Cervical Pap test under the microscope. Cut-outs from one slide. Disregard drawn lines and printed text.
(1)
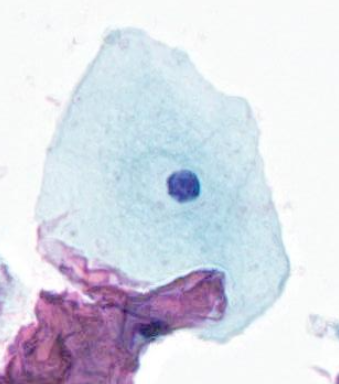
This shows intermediate squamous cell(s).
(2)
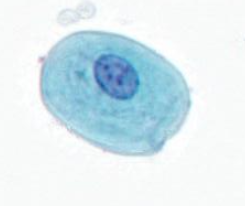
Read as squamous metaplasia.
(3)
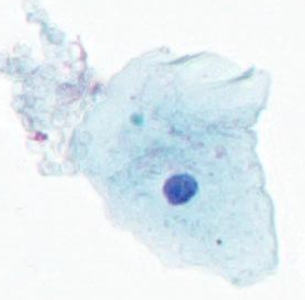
Intermediate squamous cell(s). Category: normal cellular component.
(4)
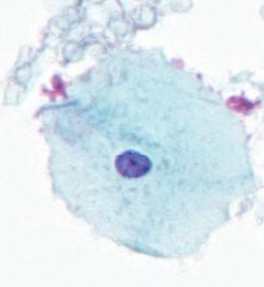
This shows intermediate squamous cell(s).
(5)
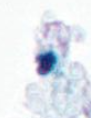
Interpretation: polymorphonuclear neutrophil(s).
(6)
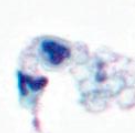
Read as polymorphonuclear neutrophil(s).
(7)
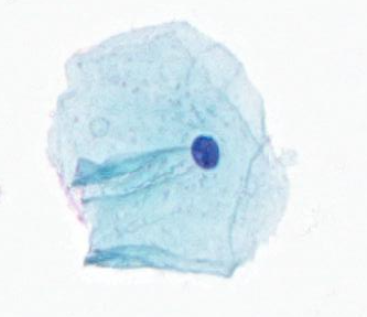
This shows intermediate squamous cell(s).
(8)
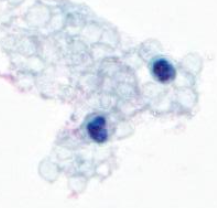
Interpretation: polymorphonuclear neutrophil(s).